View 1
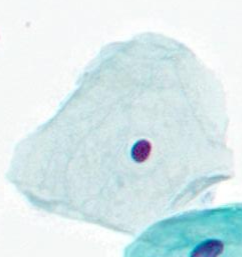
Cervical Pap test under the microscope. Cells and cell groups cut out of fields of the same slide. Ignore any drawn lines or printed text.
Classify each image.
Superficial squamous cell(s). Category: normal cellular component.
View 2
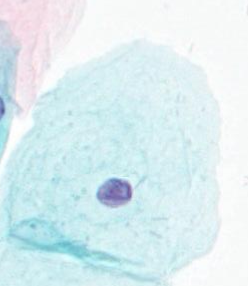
The finding here is intermediate squamous cell(s).
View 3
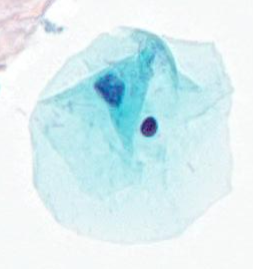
This shows superficial squamous cell(s).
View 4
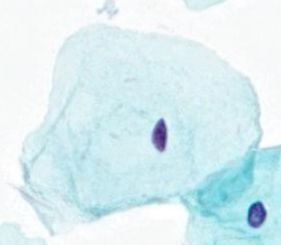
Seen here: superficial squamous cell(s) (category: normal cellular component).
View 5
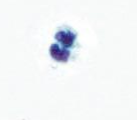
The finding here is polymorphonuclear neutrophil(s).
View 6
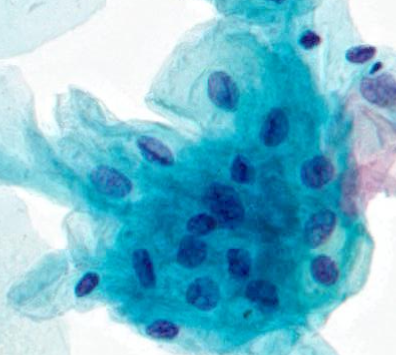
Interpretation: intermediate squamous cell(s).